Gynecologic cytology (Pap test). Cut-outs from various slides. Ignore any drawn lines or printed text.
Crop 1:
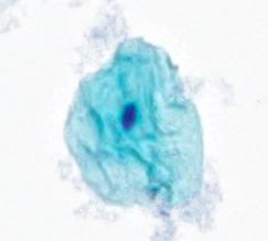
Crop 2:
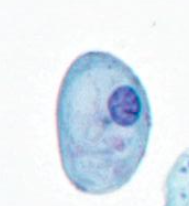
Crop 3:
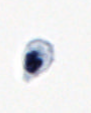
Crop 1: superficial squamous cell(s)
Crop 2: parabasal cell(s)
Crop 3: neutrophil(s)